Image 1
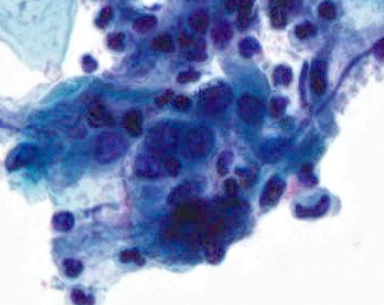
Papanicolaou-stained cervical cytology.
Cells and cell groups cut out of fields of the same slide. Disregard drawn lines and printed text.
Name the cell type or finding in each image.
Seen here: HSV-infected cell(s) (category: organism).
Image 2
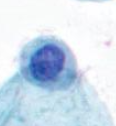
The finding here is ASC-H.
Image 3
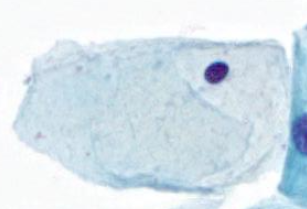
Interpretation: superficial squamous cell(s).
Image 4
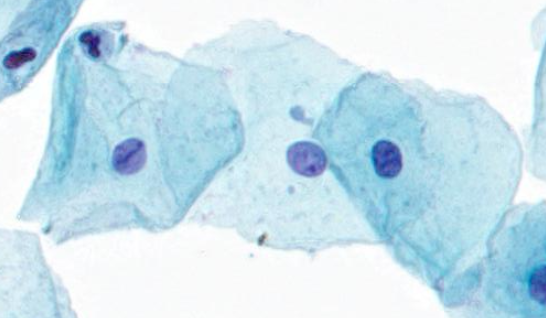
Intermediate squamous cell(s).
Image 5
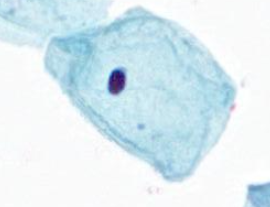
Interpretation: superficial squamous cell(s).
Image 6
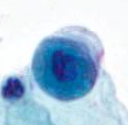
Read as squamous metaplasia.
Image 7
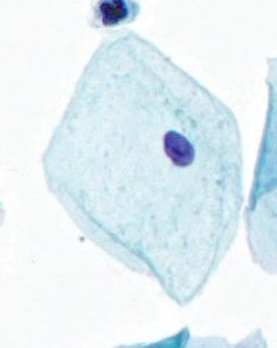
Read as intermediate squamous cell(s).
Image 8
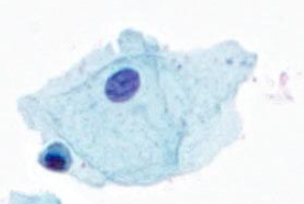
Interpretation: intermediate squamous cell(s).